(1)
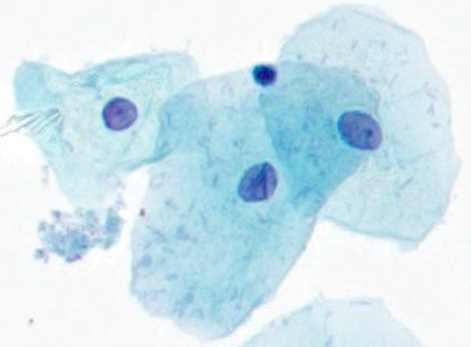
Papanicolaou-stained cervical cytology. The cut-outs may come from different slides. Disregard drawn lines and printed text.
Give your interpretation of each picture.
Interpretation: intermediate squamous cell(s).
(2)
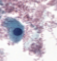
Interpretation: squamous metaplasia.
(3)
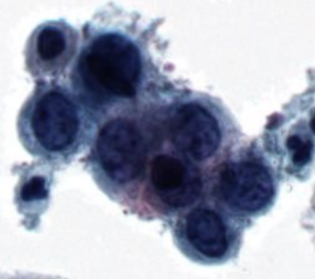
Interpretation: HSIL.
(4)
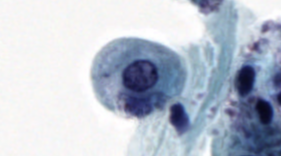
Parabasal cell(s).